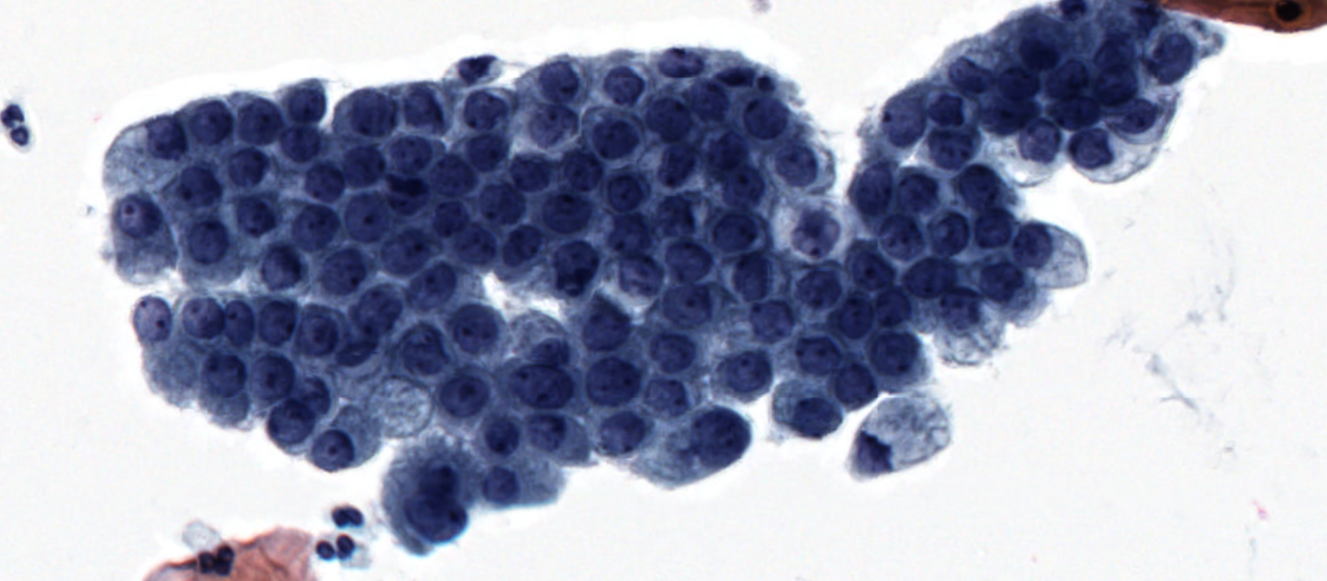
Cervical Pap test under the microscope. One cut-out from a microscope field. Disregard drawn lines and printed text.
Seen here: endocervical cell(s) (category: normal cellular component).